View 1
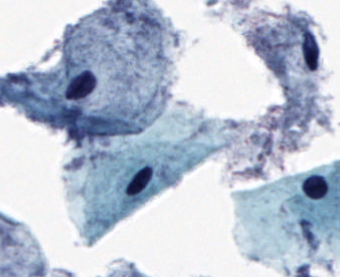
Papanicolaou-stained cervical cytology.
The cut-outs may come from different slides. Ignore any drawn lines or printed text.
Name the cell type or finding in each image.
This shows Gardnerella vaginalis (shift in flora suggestive of bacterial vaginosis).
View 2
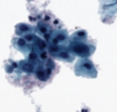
Interpretation: parabasal cell(s).
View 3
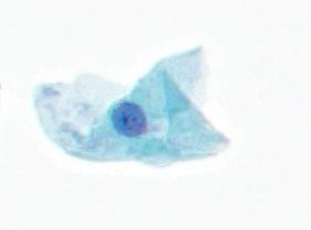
Intermediate squamous cell(s). Category: normal cellular component.
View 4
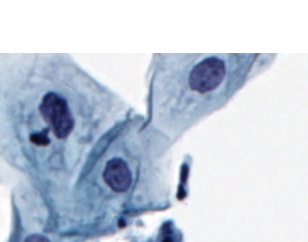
Intermediate squamous cell(s).
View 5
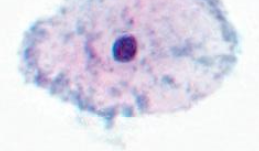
This shows superficial squamous cell(s).